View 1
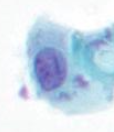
Cervical Pap test under the microscope.
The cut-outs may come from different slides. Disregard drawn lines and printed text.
Finding: squamous metaplasia
Category: non-neoplastic finding
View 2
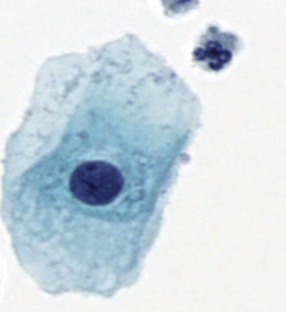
Finding: squamous cell(s) with repair
Category: non-neoplastic finding
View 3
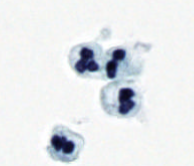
Finding: polymorphonuclear neutrophil(s)
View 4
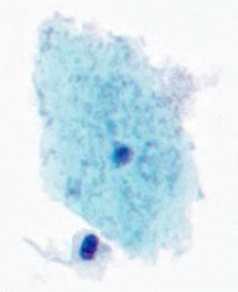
Finding: superficial squamous cell(s)
Category: normal cellular component
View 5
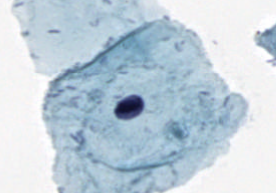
Finding: superficial squamous cell(s)
Category: normal cellular component
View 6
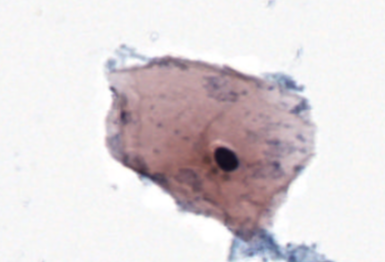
Finding: superficial squamous cell(s)
Category: normal cellular component